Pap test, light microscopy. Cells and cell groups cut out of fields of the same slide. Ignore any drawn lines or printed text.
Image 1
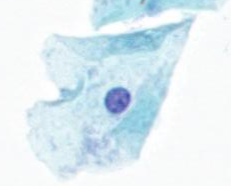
{"finding": "intermediate squamous cell(s)", "category": "normal cellular component"}
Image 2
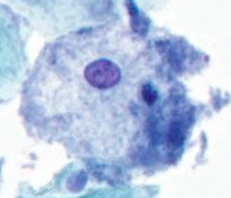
{"finding": "Gardnerella vaginalis", "category": "organism"}
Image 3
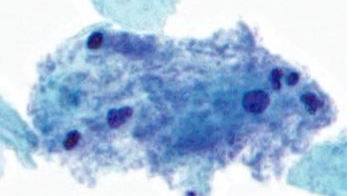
{"finding": "Gardnerella vaginalis", "category": "organism"}